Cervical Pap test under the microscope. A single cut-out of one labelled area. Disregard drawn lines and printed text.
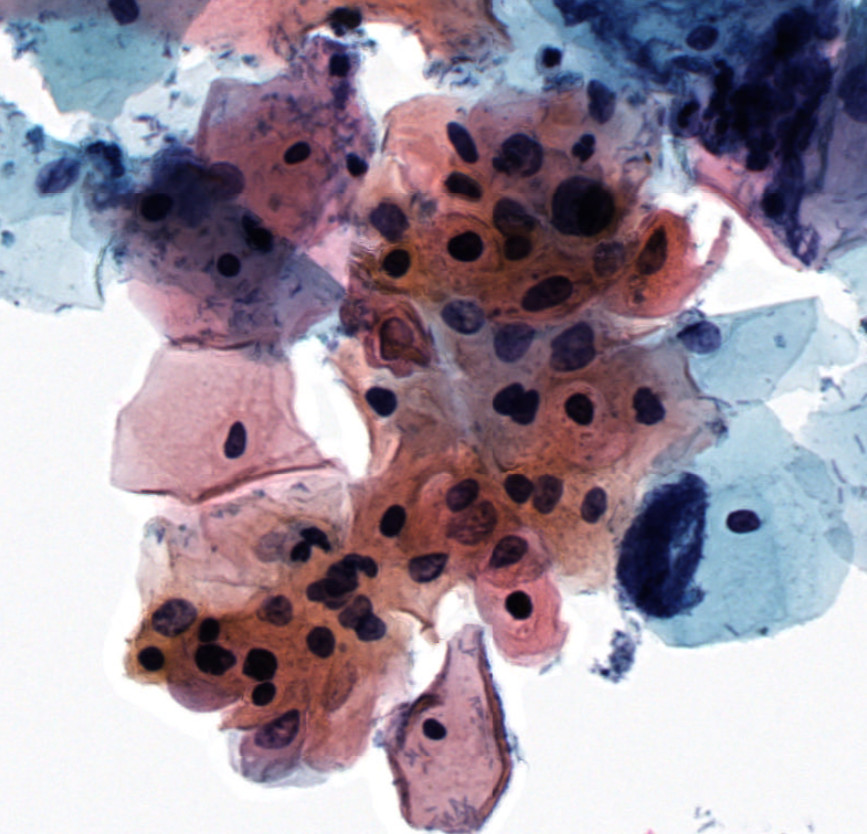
Low-grade squamous intraepithelial lesion (LSIL).